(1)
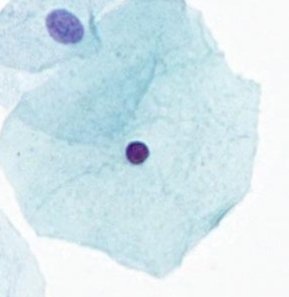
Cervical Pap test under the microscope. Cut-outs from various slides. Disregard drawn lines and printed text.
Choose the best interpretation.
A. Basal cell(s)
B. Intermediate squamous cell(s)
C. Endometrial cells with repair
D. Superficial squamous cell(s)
D. Superficial squamous cell(s)
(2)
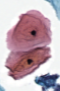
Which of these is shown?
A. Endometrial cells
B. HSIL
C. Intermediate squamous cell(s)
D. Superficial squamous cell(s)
D. Superficial squamous cell(s)
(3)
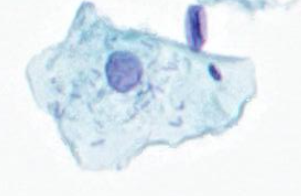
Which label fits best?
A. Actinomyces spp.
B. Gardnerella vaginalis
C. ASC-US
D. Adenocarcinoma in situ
C. ASC-US